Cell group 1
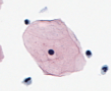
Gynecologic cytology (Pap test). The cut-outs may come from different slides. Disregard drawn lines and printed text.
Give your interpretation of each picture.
Interpretation: superficial squamous cell(s).
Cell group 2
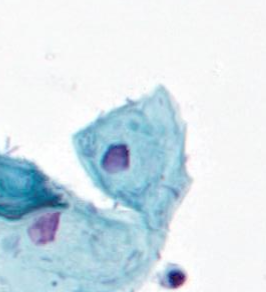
Interpretation: intermediate squamous cell(s).
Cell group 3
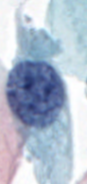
This shows endocervical cells with repair.
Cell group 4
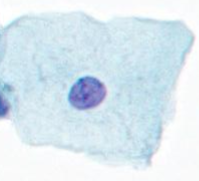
The finding here is intermediate squamous cell(s).
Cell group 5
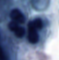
Read as polymorphonuclear neutrophil(s).
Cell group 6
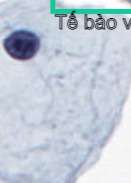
Intermediate squamous cell(s).